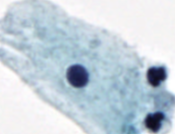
Pap test, light microscopy.
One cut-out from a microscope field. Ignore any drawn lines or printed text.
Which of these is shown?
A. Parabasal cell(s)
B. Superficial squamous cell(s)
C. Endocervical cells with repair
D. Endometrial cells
B. Superficial squamous cell(s)